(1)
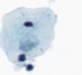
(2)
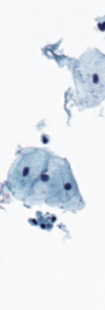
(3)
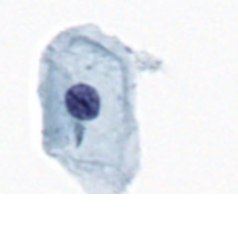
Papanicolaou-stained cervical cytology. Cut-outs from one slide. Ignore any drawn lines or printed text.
Image 1: superficial squamous cell(s)
Image 2: superficial squamous cell(s)
Image 3: intermediate squamous cell(s)